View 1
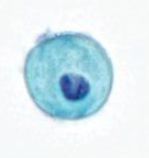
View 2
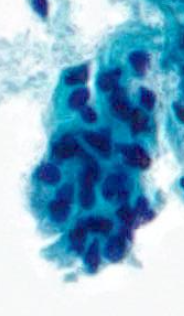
Cervical cytology, Papanicolaou stain.
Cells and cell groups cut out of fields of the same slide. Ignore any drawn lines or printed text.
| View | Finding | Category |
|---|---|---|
| 1 | squamous metaplasia | non-neoplastic finding |
| 2 | squamous metaplasia | non-neoplastic finding |